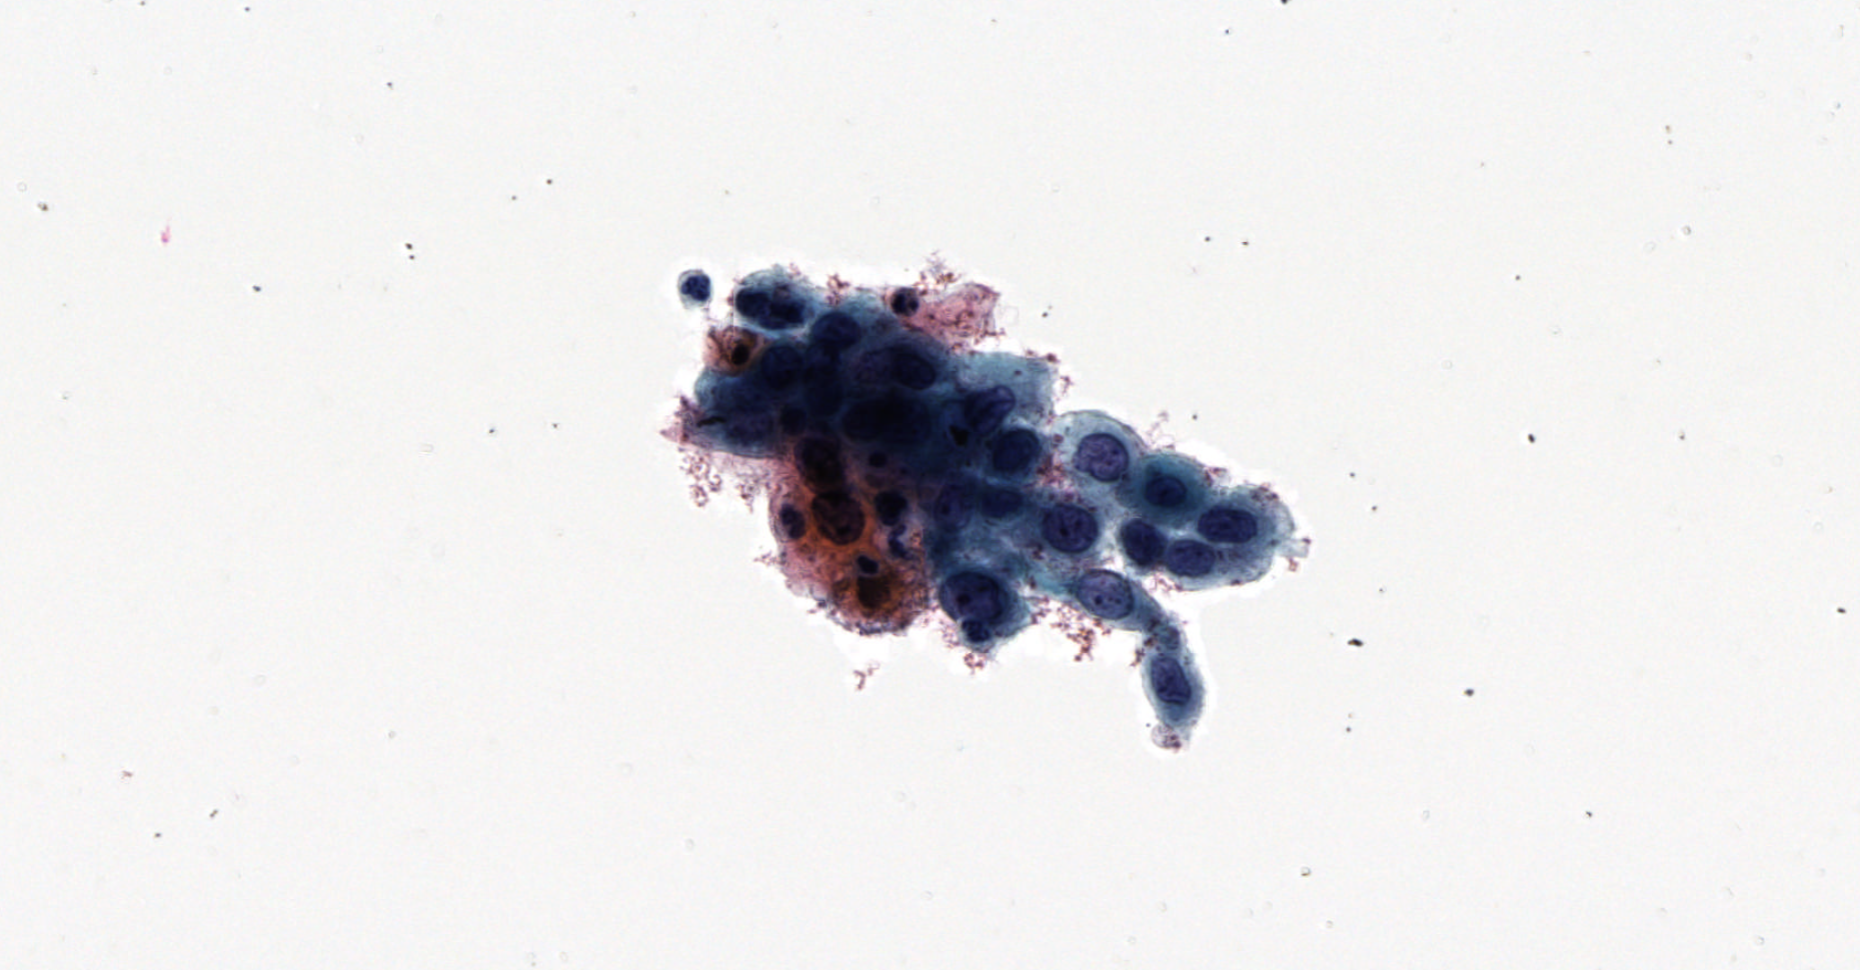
Gynecologic cytology (Pap test).
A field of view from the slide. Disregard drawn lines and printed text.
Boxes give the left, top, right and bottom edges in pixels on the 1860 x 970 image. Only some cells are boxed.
- left=507, top=169, right=1398, bottom=875: HSIL